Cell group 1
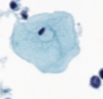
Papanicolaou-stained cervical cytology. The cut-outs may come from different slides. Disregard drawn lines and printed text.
Interpretation: superficial squamous cell(s).
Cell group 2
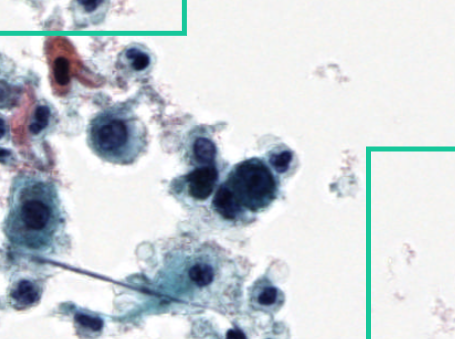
The finding here is ASC-H.
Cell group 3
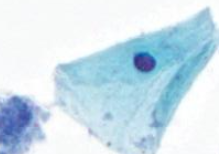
Seen here: superficial squamous cell(s) (category: normal cellular component).
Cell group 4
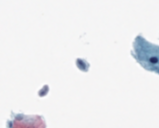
Trichomonas vaginalis. Category: organism.
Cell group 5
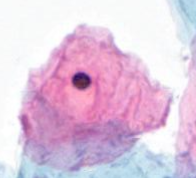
Seen here: superficial squamous cell(s) (category: normal cellular component).